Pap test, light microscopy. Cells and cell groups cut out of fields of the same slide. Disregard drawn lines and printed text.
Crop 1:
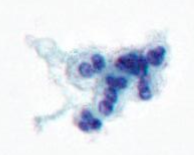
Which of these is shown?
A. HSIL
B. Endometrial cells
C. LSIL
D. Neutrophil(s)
D. Neutrophil(s)
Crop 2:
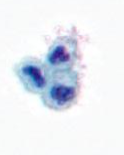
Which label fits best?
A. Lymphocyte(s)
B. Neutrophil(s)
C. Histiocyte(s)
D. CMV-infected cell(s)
B. Neutrophil(s)
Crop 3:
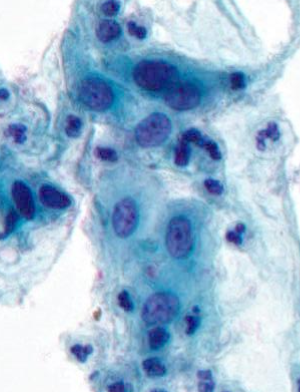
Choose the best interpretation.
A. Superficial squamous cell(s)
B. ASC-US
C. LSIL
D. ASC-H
D. ASC-H